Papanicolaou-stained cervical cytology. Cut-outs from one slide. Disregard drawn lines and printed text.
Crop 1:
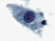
Finding: squamous metaplasia
Category: non-neoplastic finding
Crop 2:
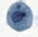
Finding: parabasal cell(s)
Category: normal cellular component
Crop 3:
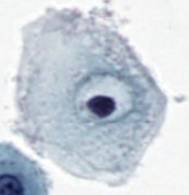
Finding: squamous cell(s) with a perinuclear halo
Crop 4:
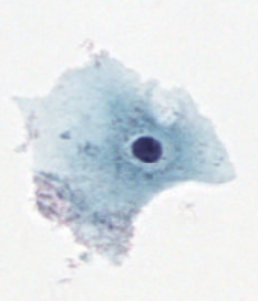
Finding: squamous cell(s) with repair
Category: non-neoplastic finding